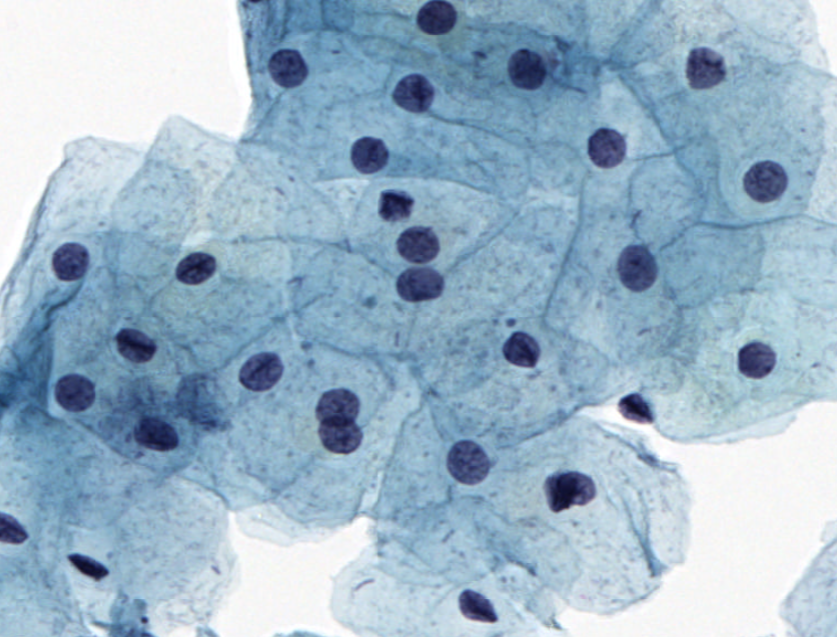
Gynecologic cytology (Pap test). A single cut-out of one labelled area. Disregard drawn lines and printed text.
{"finding": "intermediate squamous cell(s)", "category": "normal cellular component"}